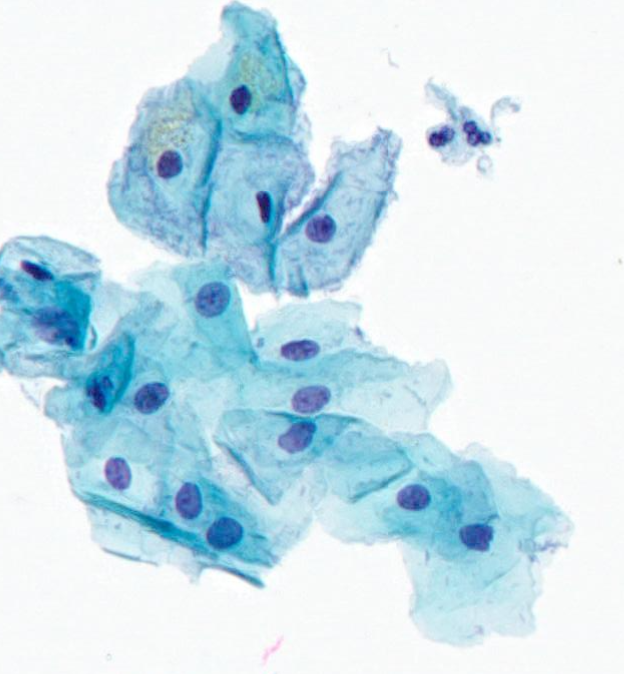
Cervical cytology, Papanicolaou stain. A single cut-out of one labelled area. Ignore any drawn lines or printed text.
{"finding": "intermediate squamous cell(s)", "category": "normal cellular component"}